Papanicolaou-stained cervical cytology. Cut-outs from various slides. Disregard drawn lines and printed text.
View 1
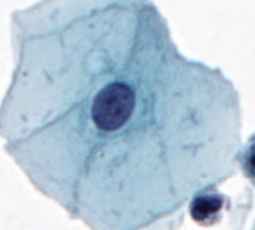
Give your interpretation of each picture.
The finding here is intermediate squamous cell(s).
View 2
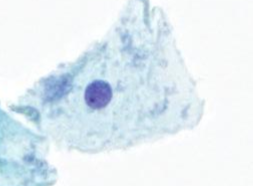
Seen here: shift in flora suggestive of bacterial vaginosis (category: organism).
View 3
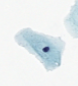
Read as superficial squamous cell(s).
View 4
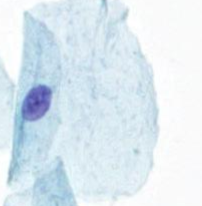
Intermediate squamous cell(s).
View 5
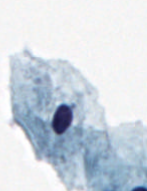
Intermediate squamous cell(s).